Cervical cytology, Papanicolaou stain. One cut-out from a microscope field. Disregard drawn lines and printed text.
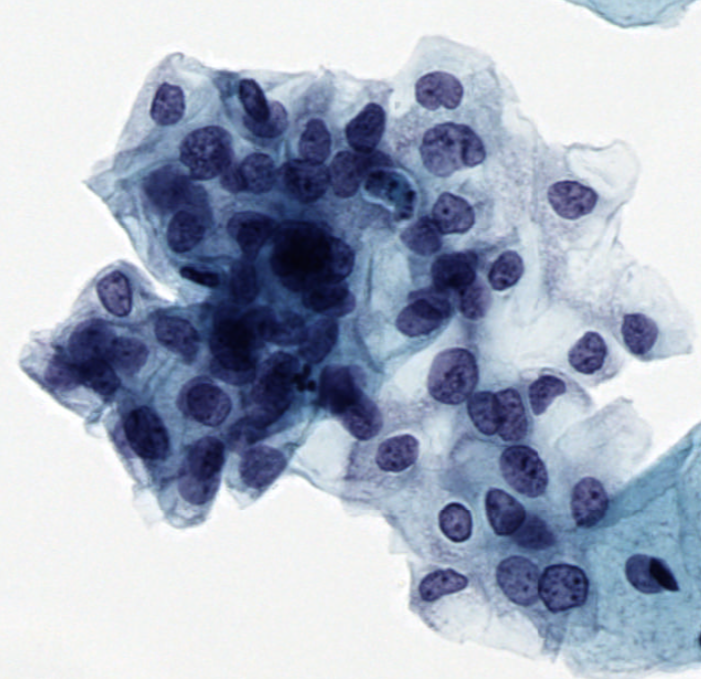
The finding here is LSIL.